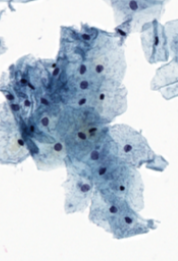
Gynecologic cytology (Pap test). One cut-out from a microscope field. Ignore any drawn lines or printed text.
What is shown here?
Intermediate squamous cell(s). Category: normal cellular component.